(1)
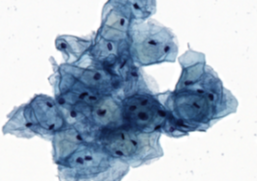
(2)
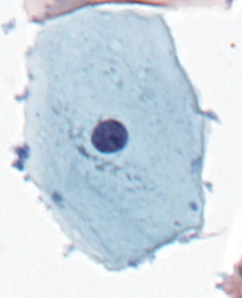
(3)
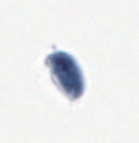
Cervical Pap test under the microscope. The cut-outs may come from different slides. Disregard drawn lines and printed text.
Image 1: superficial squamous cell(s)
Image 2: intermediate squamous cell(s)
Image 3: Trichomonas vaginalis